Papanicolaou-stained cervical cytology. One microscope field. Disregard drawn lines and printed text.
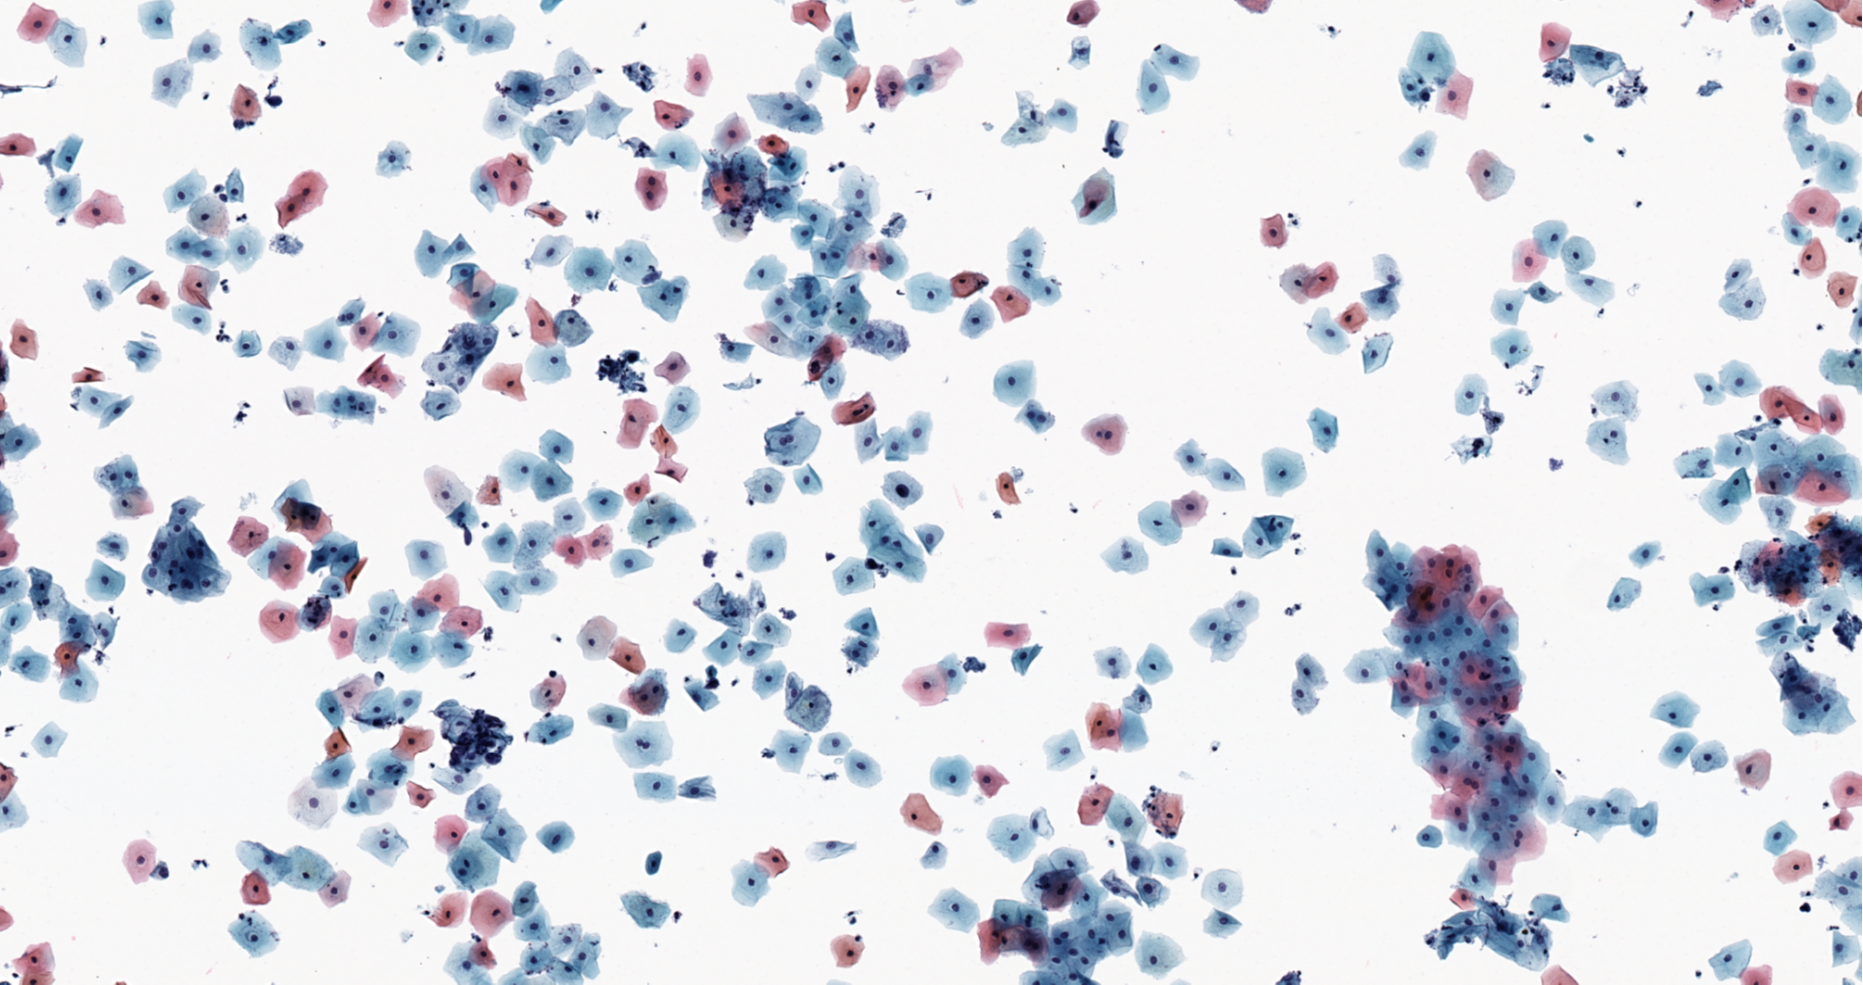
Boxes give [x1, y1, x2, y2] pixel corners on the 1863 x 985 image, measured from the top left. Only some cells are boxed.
- [136, 490, 236, 608]: intermediate squamous cell(s)
- [877, 456, 935, 522]: low-grade squamous intraepithelial lesion (LSIL)